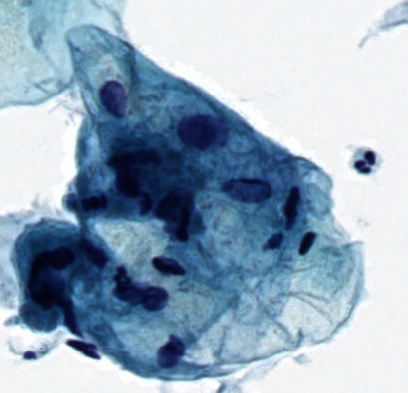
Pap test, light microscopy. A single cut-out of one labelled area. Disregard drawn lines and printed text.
This shows squamous cell(s) with repair.